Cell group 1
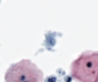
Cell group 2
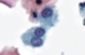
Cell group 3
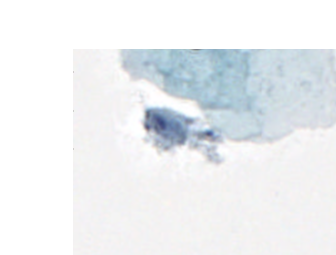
Cervical cytology, Papanicolaou stain.
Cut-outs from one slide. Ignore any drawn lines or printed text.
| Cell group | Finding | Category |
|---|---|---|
| 1 | Trichomonas vaginalis | organism |
| 2 | endocervical cell(s) | normal cellular component |
| 3 | Trichomonas vaginalis | organism |